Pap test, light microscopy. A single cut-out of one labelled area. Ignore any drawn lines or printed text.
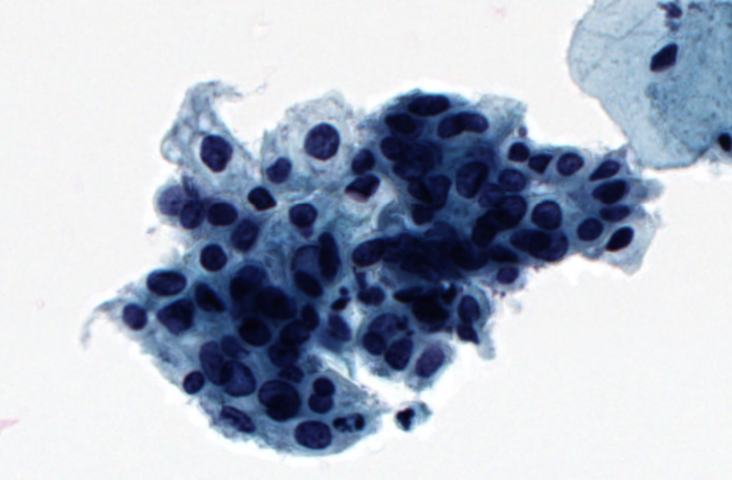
Finding: parabasal cell(s)
Category: normal cellular component